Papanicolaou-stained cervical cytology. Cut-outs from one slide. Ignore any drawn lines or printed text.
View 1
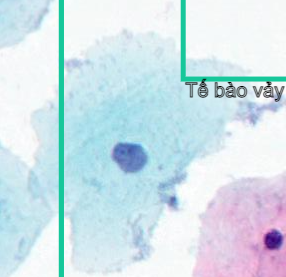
Seen here: intermediate squamous cell(s) (category: normal cellular component).
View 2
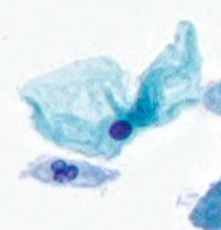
Superficial squamous cell(s). Category: normal cellular component.
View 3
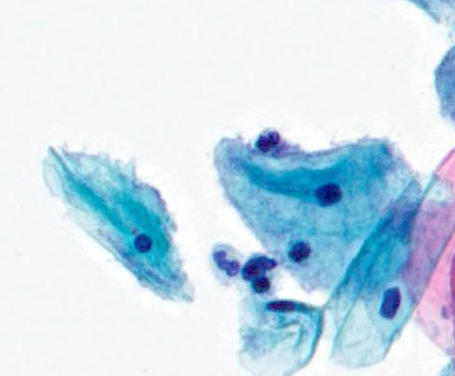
Interpretation: superficial squamous cell(s).
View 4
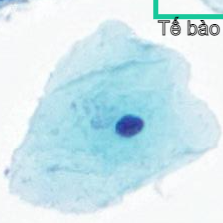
Seen here: intermediate squamous cell(s) (category: normal cellular component).
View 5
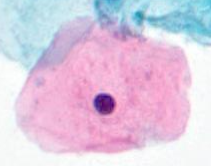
Interpretation: superficial squamous cell(s).
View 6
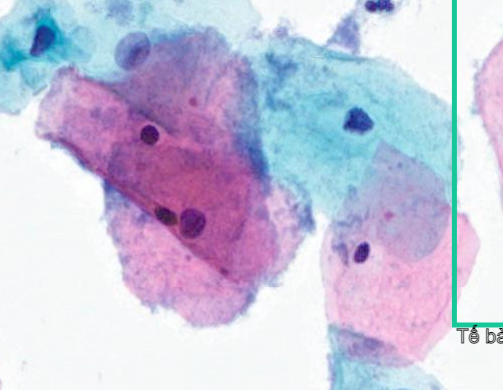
Read as superficial squamous cell(s).
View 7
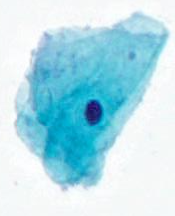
Interpretation: superficial squamous cell(s).
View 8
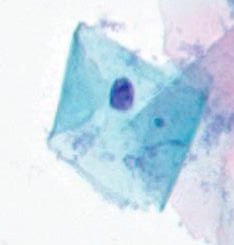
Interpretation: intermediate squamous cell(s).